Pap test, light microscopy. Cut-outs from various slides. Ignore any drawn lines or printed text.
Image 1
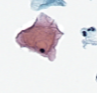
This shows superficial squamous cell(s).
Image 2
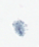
The finding here is Trichomonas vaginalis.
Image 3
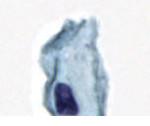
Seen here: intermediate squamous cell(s) (category: normal cellular component).
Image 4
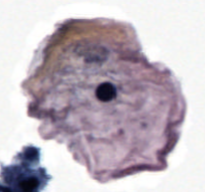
The finding here is superficial squamous cell(s).
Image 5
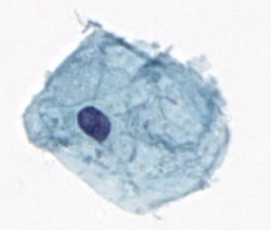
This shows intermediate squamous cell(s).
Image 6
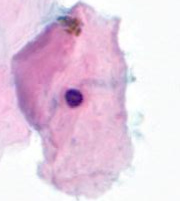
Superficial squamous cell(s). Category: normal cellular component.
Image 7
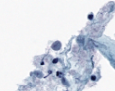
This shows Trichomonas vaginalis.
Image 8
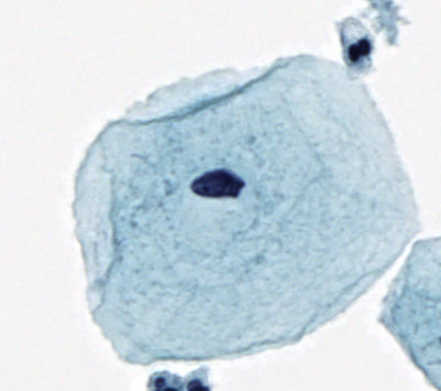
This shows intermediate squamous cell(s).